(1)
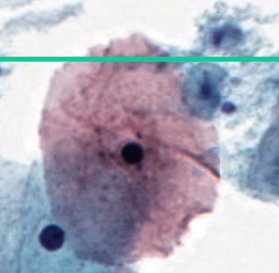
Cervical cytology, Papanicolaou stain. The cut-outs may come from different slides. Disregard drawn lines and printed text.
{"finding": "Gardnerella vaginalis", "category": "organism"}
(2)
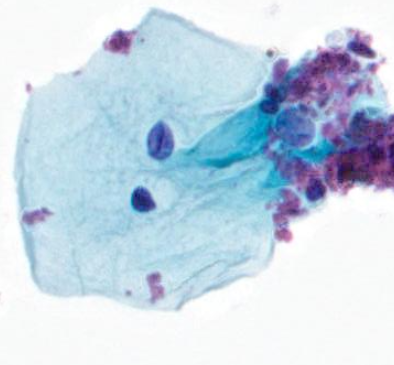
{"finding": "intermediate squamous cell(s)", "category": "normal cellular component"}
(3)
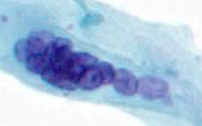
{"finding": "HSV-infected cell(s)", "category": "organism"}
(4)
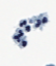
{"finding": "neutrophil(s)"}
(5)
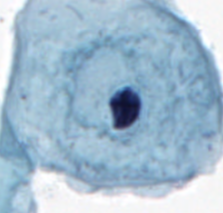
{"finding": "superficial squamous cell(s)", "category": "normal cellular component"}